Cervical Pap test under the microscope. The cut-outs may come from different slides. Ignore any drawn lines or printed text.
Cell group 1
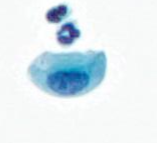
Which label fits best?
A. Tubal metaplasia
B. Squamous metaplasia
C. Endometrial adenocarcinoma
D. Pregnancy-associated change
B. Squamous metaplasia
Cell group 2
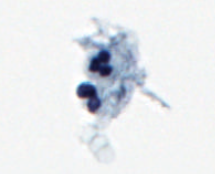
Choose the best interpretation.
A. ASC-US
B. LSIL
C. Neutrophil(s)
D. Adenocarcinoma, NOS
C. Neutrophil(s)